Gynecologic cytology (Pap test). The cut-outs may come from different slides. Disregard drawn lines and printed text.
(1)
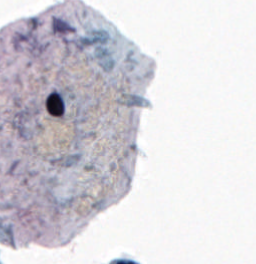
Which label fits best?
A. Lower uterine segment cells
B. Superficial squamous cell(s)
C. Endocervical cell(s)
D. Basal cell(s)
B. Superficial squamous cell(s)
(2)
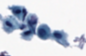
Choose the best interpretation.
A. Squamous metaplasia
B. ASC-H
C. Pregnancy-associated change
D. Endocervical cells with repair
A. Squamous metaplasia